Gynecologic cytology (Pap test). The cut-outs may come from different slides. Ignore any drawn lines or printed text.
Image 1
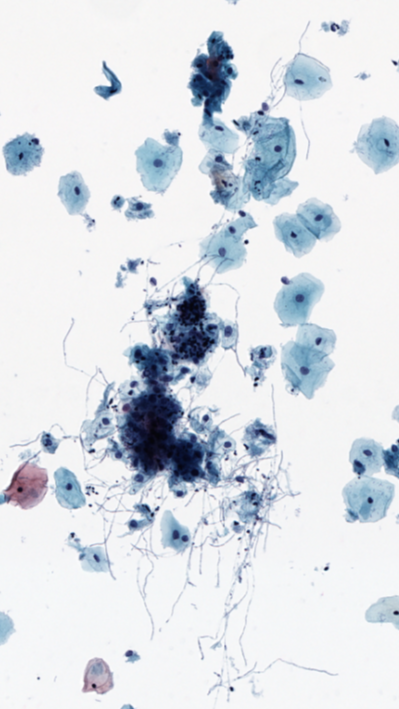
Candida spp.
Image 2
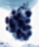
Endocervical cell(s).
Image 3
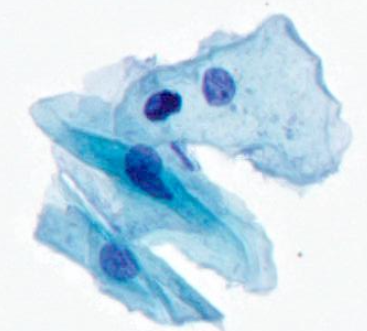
Seen here: intermediate squamous cell(s) (category: normal cellular component).
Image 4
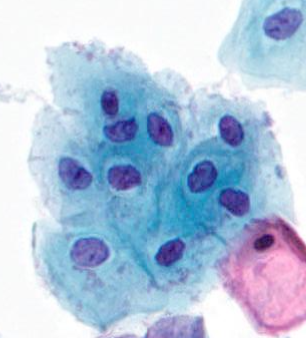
Atypical squamous cells of undetermined significance (ASC-US).
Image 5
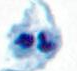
The finding here is neutrophil(s).
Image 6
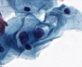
This shows low-grade squamous intraepithelial lesion (LSIL).
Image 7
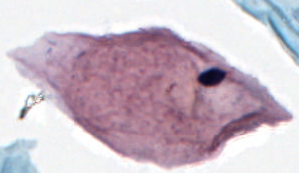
Interpretation: superficial squamous cell(s).
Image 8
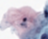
The finding here is superficial squamous cell(s).